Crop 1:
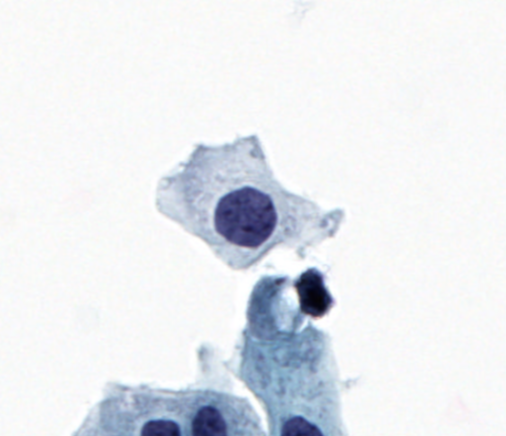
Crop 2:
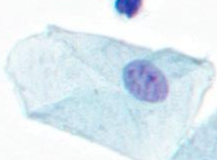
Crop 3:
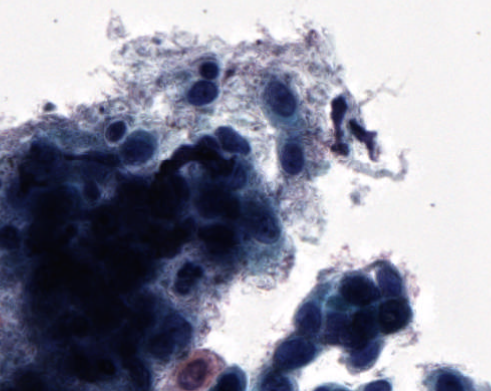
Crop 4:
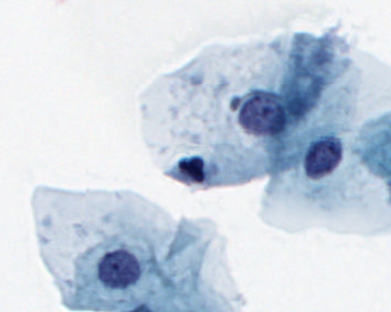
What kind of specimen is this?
Pap test, light microscopy.
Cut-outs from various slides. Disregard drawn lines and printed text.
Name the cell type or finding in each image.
Crop 1: LSIL
Crop 2: intermediate squamous cell(s)
Crop 3: squamous cell carcinoma
Crop 4: intermediate squamous cell(s)